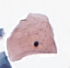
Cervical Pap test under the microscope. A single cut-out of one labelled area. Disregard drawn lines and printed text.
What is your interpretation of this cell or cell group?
Read as superficial squamous cell(s).